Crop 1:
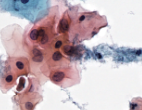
Gynecologic cytology (Pap test).
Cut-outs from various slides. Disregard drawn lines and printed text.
ASC-US. Category: epithelial cell abnormality, squamous.
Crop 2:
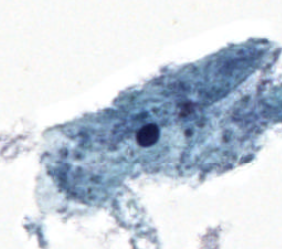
The finding here is Gardnerella vaginalis (shift in flora suggestive of bacterial vaginosis).
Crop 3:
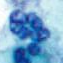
The finding here is neutrophil(s).
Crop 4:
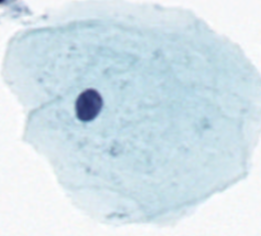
Superficial squamous cell(s). Category: normal cellular component.
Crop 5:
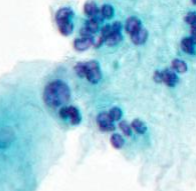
Read as neutrophil(s).
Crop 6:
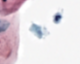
The finding here is Trichomonas vaginalis.